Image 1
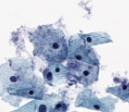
Papanicolaou-stained cervical cytology.
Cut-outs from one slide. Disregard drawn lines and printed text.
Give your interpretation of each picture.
Shift in flora suggestive of bacterial vaginosis.
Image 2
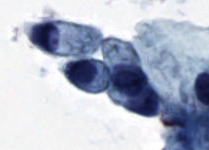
Endocervical glandular cell(s).
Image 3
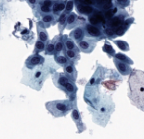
Read as squamous metaplasia.
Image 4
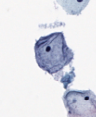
Shift in flora suggestive of bacterial vaginosis. Category: organism.
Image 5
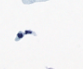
The finding here is polymorphonuclear neutrophil(s).
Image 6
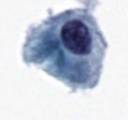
Read as squamous metaplasia.
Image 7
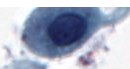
Parabasal cell(s).
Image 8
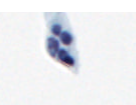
Polymorphonuclear neutrophil(s).